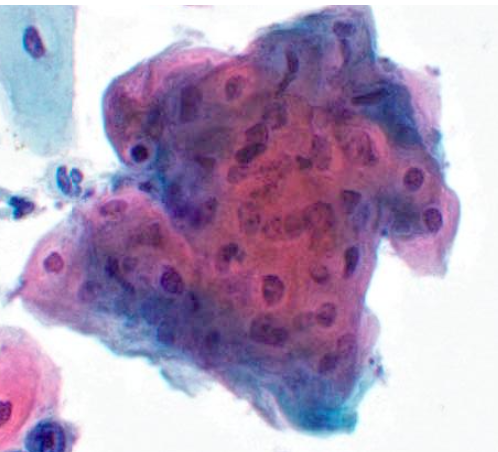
Cervical cytology, Papanicolaou stain.
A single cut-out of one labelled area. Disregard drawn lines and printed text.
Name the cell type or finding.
The finding here is keratotic change.